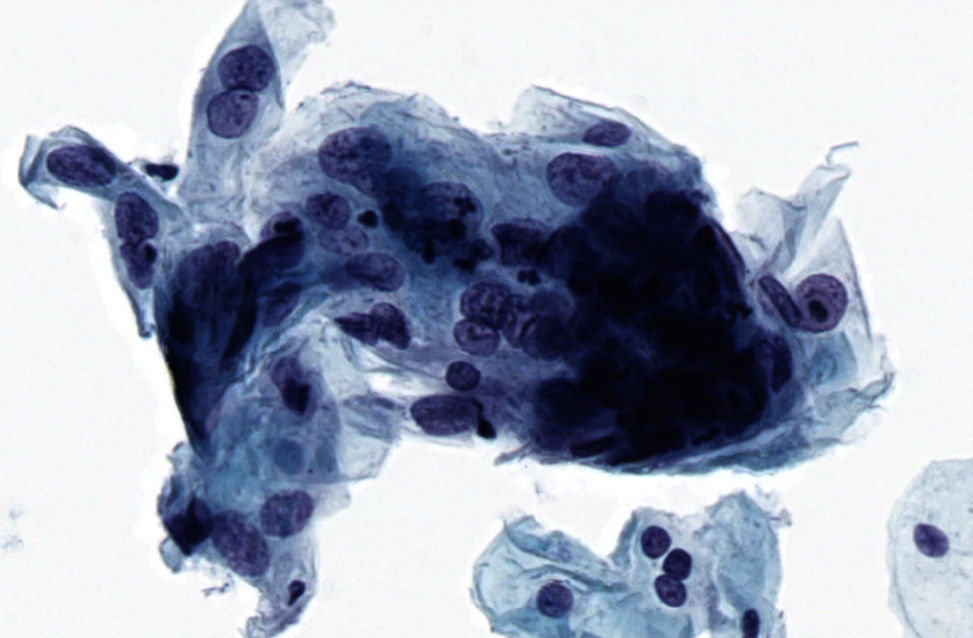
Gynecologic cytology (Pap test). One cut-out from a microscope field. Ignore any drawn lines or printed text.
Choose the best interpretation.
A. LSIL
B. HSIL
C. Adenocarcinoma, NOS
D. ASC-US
B. HSIL